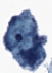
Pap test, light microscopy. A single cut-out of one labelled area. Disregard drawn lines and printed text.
Shift in flora suggestive of bacterial vaginosis. Category: organism.